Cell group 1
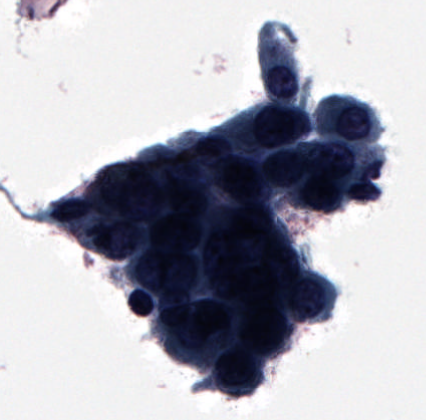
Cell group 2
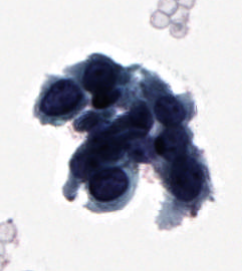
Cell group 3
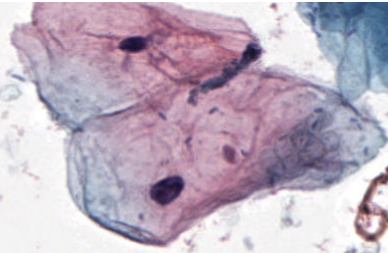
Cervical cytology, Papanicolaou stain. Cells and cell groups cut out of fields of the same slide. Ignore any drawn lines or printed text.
Cell group 1: atypical endocervical cells, not otherwise specified
Cell group 2: atypical glandular cells, not otherwise specified (AGC-NOS)
Cell group 3: superficial squamous cell(s)